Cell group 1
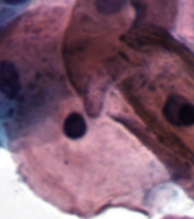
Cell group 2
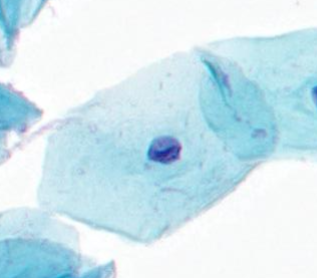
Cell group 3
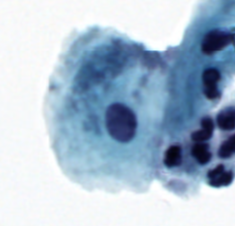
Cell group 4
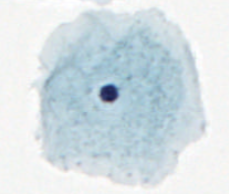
Gynecologic cytology (Pap test).
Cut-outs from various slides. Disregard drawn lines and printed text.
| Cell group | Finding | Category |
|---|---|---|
| 1 | superficial squamous cell(s) | normal cellular component |
| 2 | intermediate squamous cell(s) | normal cellular component |
| 3 | intermediate squamous cell(s) | normal cellular component |
| 4 | superficial squamous cell(s) | normal cellular component |